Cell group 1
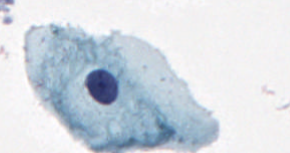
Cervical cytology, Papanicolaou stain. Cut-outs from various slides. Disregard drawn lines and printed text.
Finding: intermediate squamous cell(s)
Category: normal cellular component
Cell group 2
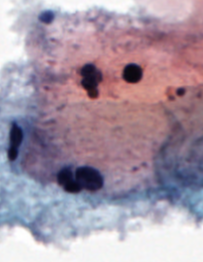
Finding: superficial squamous cell(s)
Category: normal cellular component
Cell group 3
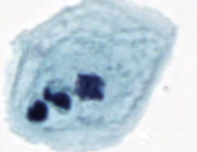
Finding: superficial squamous cell(s)
Category: normal cellular component
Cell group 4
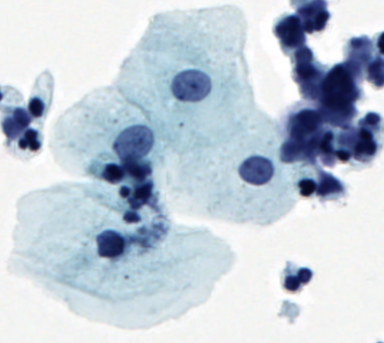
Finding: intermediate squamous cell(s)
Category: normal cellular component
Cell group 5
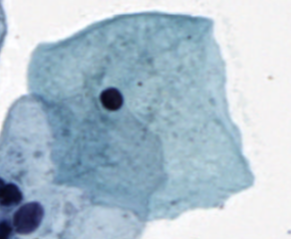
Finding: superficial squamous cell(s)
Category: normal cellular component
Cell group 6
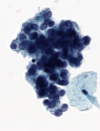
Finding: high-grade squamous intraepithelial lesion (HSIL)
Category: epithelial cell abnormality, squamous